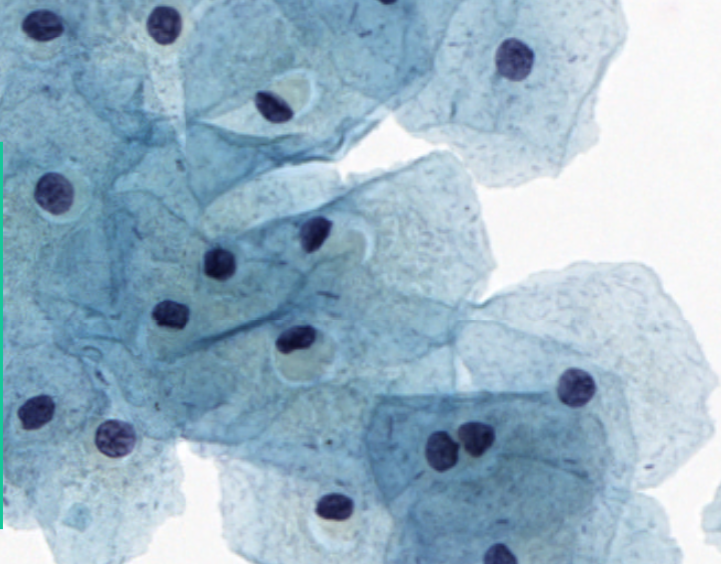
Pap test, light microscopy.
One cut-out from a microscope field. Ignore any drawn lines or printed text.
This shows intermediate squamous cell(s).